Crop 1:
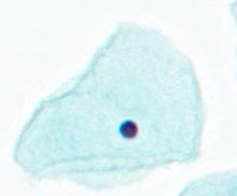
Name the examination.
Papanicolaou-stained cervical cytology.
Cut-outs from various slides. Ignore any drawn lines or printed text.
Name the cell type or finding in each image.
Superficial squamous cell(s).
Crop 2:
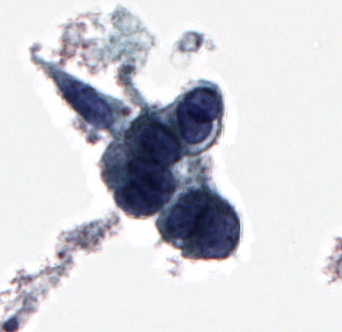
High-grade squamous intraepithelial lesion (HSIL).
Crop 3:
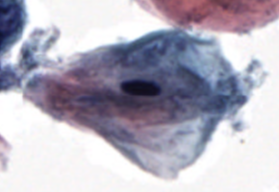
Read as superficial squamous cell(s).
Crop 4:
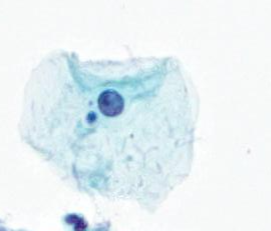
Intermediate squamous cell(s).